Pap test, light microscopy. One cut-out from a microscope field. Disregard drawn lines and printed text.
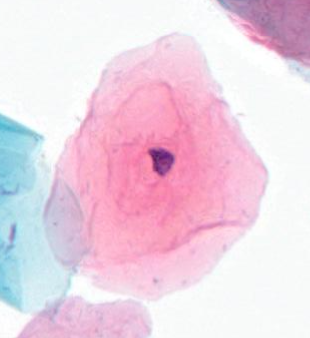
Interpretation: superficial squamous cell(s).